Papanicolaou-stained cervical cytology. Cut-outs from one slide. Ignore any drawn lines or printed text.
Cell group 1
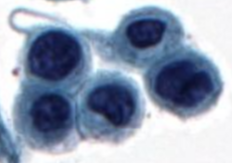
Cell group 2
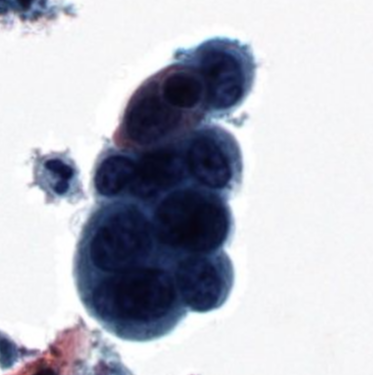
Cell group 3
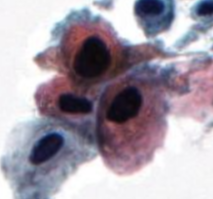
Cell group 1: high-grade squamous intraepithelial lesion (HSIL)
Cell group 2: high-grade squamous intraepithelial lesion (HSIL)
Cell group 3: squamous cell carcinoma (SCC)